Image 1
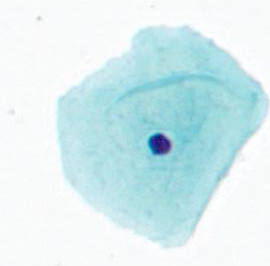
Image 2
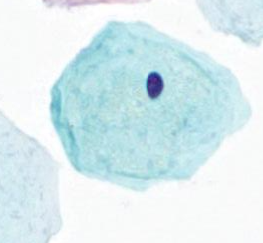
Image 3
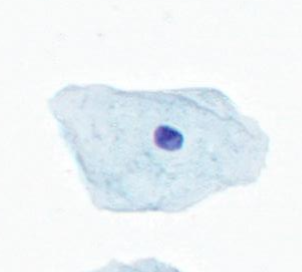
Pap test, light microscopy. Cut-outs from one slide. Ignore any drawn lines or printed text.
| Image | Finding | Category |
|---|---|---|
| 1 | superficial squamous cell(s) | normal cellular component |
| 2 | superficial squamous cell(s) | normal cellular component |
| 3 | intermediate squamous cell(s) | normal cellular component |